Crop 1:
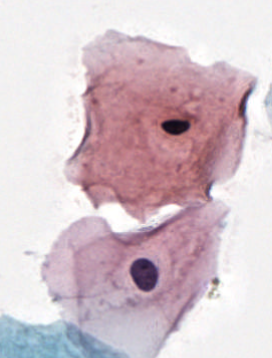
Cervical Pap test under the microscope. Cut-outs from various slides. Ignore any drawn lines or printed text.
Superficial squamous cell(s).
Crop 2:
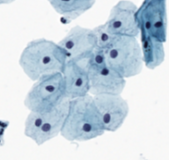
Superficial squamous cell(s).
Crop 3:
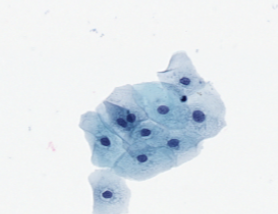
This shows intermediate squamous cell(s).
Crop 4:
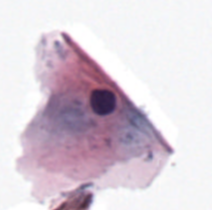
Interpretation: superficial squamous cell(s).
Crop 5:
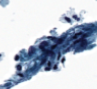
Polymorphonuclear neutrophil(s).